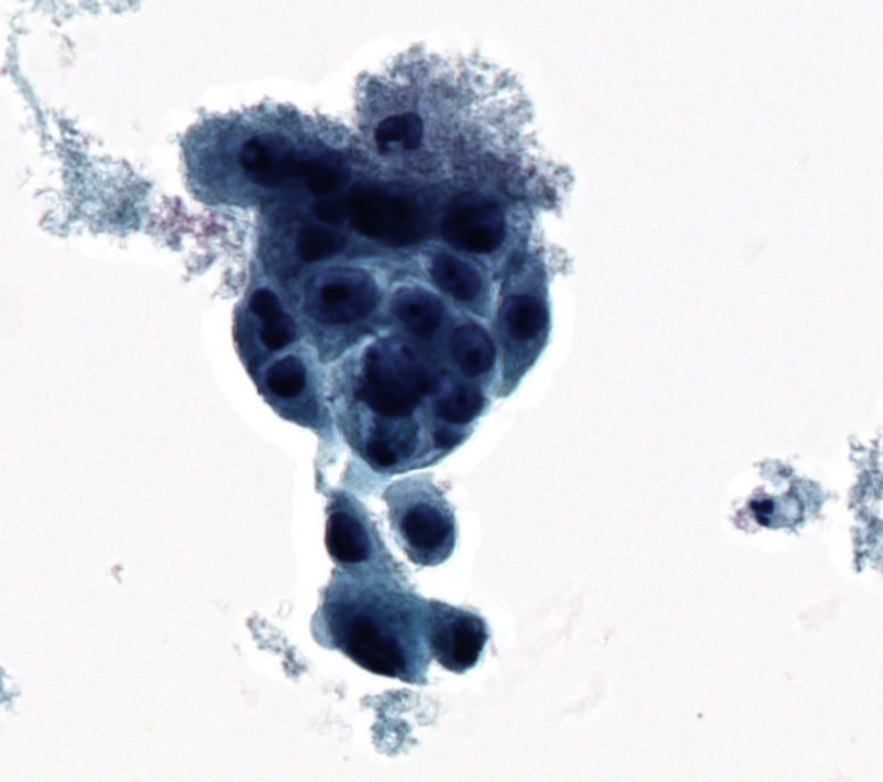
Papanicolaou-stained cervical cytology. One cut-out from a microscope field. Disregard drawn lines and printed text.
This shows endocervical glandular cell(s).